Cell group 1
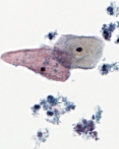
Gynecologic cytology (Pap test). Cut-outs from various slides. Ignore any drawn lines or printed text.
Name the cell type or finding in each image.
Interpretation: superficial squamous cell(s).
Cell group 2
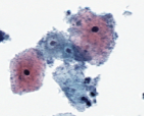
The finding here is shift in flora suggestive of bacterial vaginosis.
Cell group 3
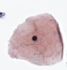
Interpretation: superficial squamous cell(s).
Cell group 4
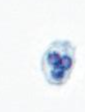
Interpretation: neutrophil(s).
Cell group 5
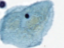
Interpretation: superficial squamous cell(s).
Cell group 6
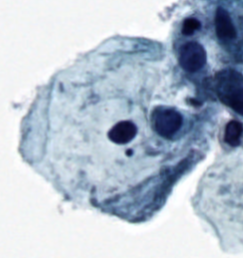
Interpretation: superficial squamous cell(s).
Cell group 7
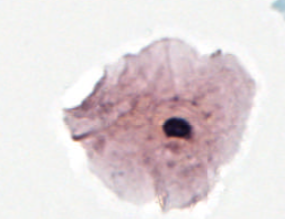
Superficial squamous cell(s). Category: normal cellular component.
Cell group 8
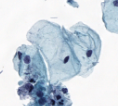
The finding here is superficial squamous cell(s).